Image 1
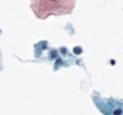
Cervical cytology, Papanicolaou stain.
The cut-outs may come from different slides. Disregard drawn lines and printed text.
Trichomonas vaginalis. Category: organism.
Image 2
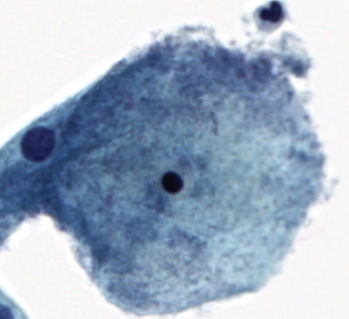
Seen here: Gardnerella vaginalis (shift in flora suggestive of bacterial vaginosis) (category: organism).
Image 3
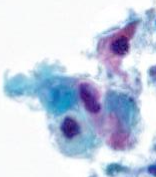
Seen here: squamous cell carcinoma (category: epithelial cell abnormality, squamous).
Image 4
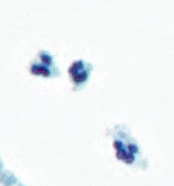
This shows neutrophil(s).
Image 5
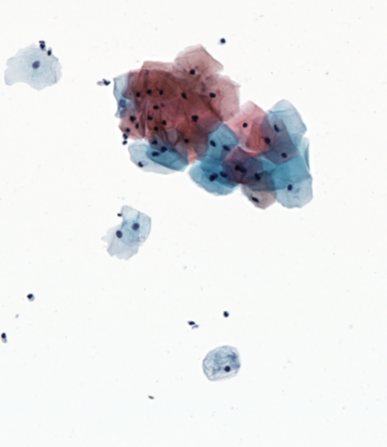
Superficial squamous cell(s).